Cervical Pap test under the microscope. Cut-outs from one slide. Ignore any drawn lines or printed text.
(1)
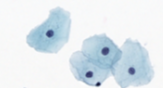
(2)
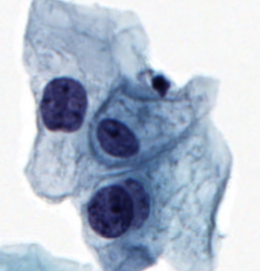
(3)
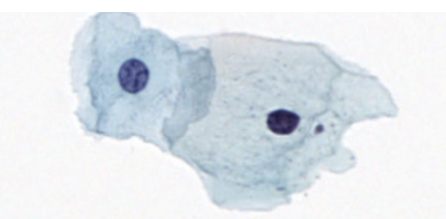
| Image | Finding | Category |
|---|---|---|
| 1 | intermediate squamous cell(s) | normal cellular component |
| 2 | ASC-US | epithelial cell abnormality, squamous |
| 3 | intermediate squamous cell(s) | normal cellular component |